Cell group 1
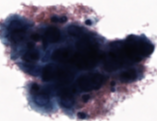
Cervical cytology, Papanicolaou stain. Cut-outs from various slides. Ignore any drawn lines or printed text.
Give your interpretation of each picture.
Read as cellular changes consistent with herpes simplex virus.
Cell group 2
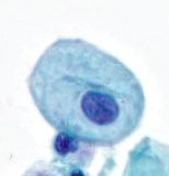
Atypical squamous cells, cannot exclude HSIL (ASC-H). Category: epithelial cell abnormality, squamous.
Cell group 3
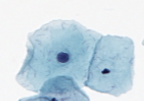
Read as intermediate squamous cell(s).